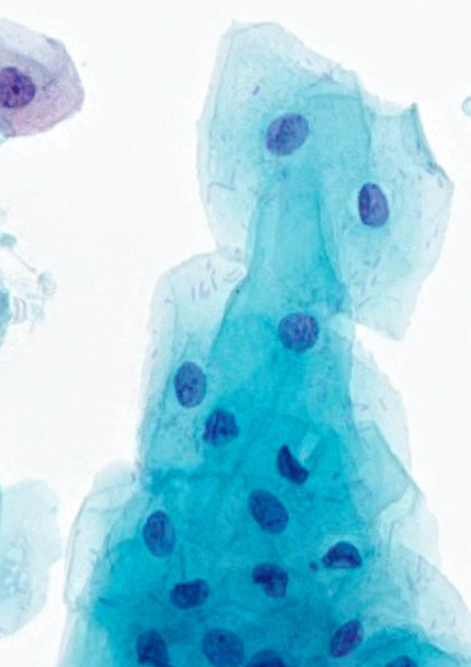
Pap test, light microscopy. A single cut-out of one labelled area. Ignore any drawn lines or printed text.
{"finding": "intermediate squamous cell(s)", "category": "normal cellular component"}